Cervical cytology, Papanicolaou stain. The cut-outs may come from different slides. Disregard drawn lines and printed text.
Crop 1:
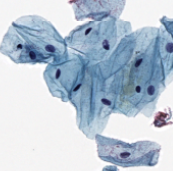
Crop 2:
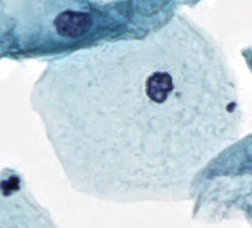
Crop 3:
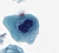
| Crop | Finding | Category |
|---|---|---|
| 1 | intermediate squamous cell(s) | normal cellular component |
| 2 | intermediate squamous cell(s) | normal cellular component |
| 3 | ASC-US | epithelial cell abnormality, squamous |